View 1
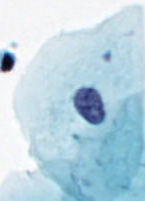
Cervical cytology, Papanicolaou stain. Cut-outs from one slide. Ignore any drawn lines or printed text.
Finding: intermediate squamous cell(s)
Category: normal cellular component
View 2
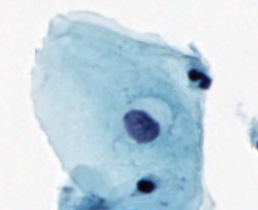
Finding: intermediate squamous cell(s)
Category: normal cellular component
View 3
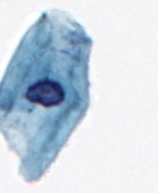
Finding: intermediate squamous cell(s)
Category: normal cellular component
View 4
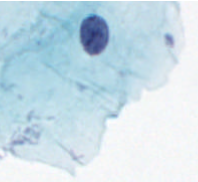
Finding: intermediate squamous cell(s)
Category: normal cellular component
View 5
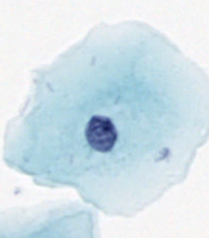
Finding: intermediate squamous cell(s)
Category: normal cellular component